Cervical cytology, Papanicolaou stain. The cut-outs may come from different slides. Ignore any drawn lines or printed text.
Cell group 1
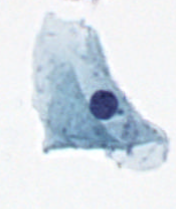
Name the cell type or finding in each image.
This shows intermediate squamous cell(s).
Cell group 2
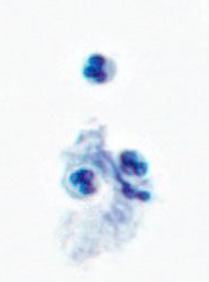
Interpretation: neutrophil(s).
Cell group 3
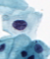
Read as atypical squamous cells of undetermined significance (ASC-US).
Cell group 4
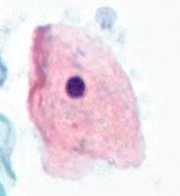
Read as superficial squamous cell(s).
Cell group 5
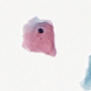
Superficial squamous cell(s). Category: normal cellular component.
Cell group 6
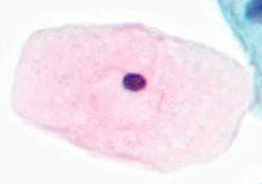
Seen here: superficial squamous cell(s) (category: normal cellular component).
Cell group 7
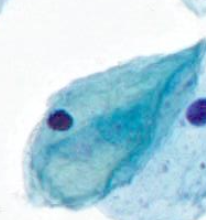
Seen here: superficial squamous cell(s) (category: normal cellular component).
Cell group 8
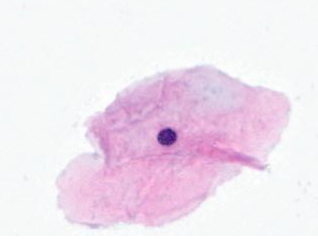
This shows superficial squamous cell(s).